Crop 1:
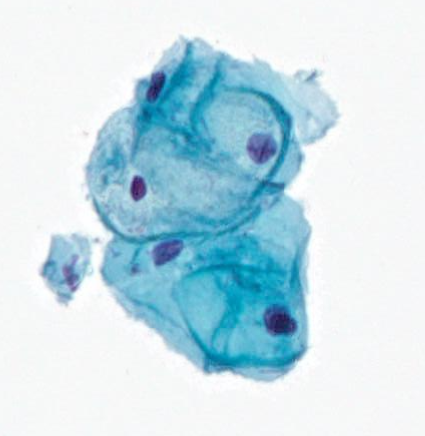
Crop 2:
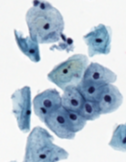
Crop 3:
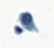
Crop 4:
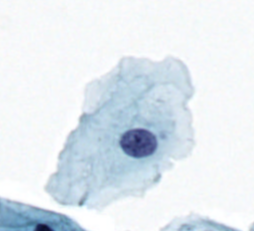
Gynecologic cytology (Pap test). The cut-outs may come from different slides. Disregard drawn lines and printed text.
Crop 1: intermediate squamous cell(s)
Crop 2: intermediate squamous cell(s)
Crop 3: ASC-H
Crop 4: intermediate squamous cell(s)